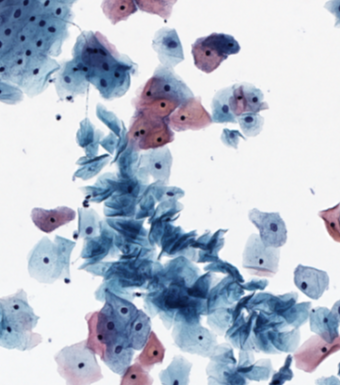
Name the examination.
Pap test, light microscopy.
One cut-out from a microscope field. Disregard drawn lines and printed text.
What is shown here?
Fungal organisms morphologically consistent with Candida spp.